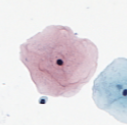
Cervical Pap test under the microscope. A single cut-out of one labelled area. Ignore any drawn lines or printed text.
Superficial squamous cell(s). Category: normal cellular component.